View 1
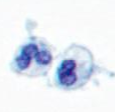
Pap test, light microscopy.
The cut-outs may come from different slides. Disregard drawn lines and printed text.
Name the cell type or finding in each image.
The finding here is polymorphonuclear neutrophil(s).
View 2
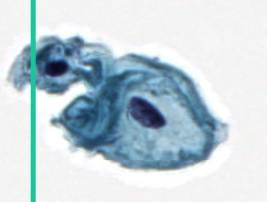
The finding here is intermediate squamous cell(s).
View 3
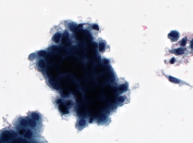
Read as squamous cell carcinoma (SCC).
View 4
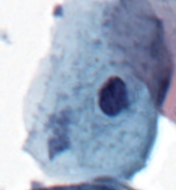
Intermediate squamous cell(s).
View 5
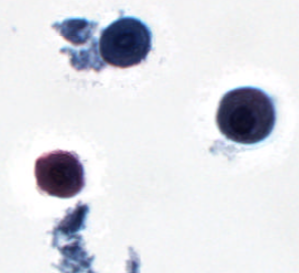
Read as basal cell(s).
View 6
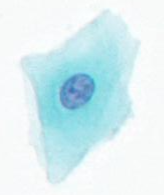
Seen here: intermediate squamous cell(s) (category: normal cellular component).
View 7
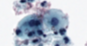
This shows parabasal cell(s).
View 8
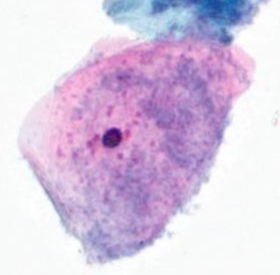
Interpretation: shift in flora suggestive of bacterial vaginosis.